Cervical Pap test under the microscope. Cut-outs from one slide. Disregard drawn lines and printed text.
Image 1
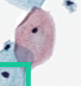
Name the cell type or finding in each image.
Superficial squamous cell(s).
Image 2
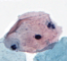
The finding here is superficial squamous cell(s).
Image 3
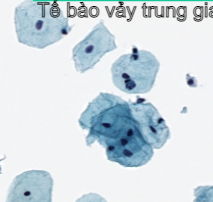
Seen here: intermediate squamous cell(s) (category: normal cellular component).